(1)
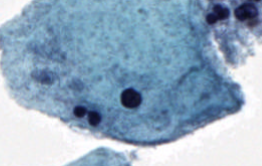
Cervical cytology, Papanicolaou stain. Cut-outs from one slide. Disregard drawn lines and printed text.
Finding: superficial squamous cell(s)
Category: normal cellular component
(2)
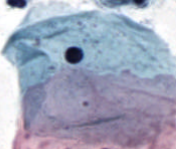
Finding: superficial squamous cell(s)
Category: normal cellular component
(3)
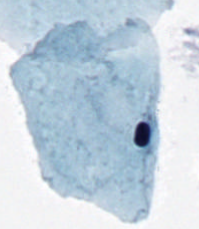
Finding: superficial squamous cell(s)
Category: normal cellular component
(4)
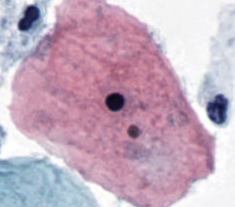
Finding: superficial squamous cell(s)
Category: normal cellular component
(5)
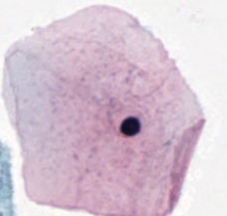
Finding: superficial squamous cell(s)
Category: normal cellular component
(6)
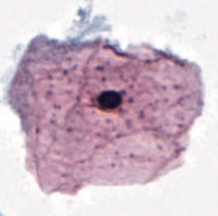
Finding: superficial squamous cell(s)
Category: normal cellular component
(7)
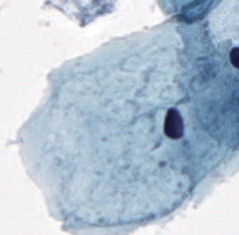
Finding: superficial squamous cell(s)
Category: normal cellular component
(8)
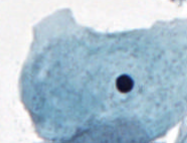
Finding: superficial squamous cell(s)
Category: normal cellular component